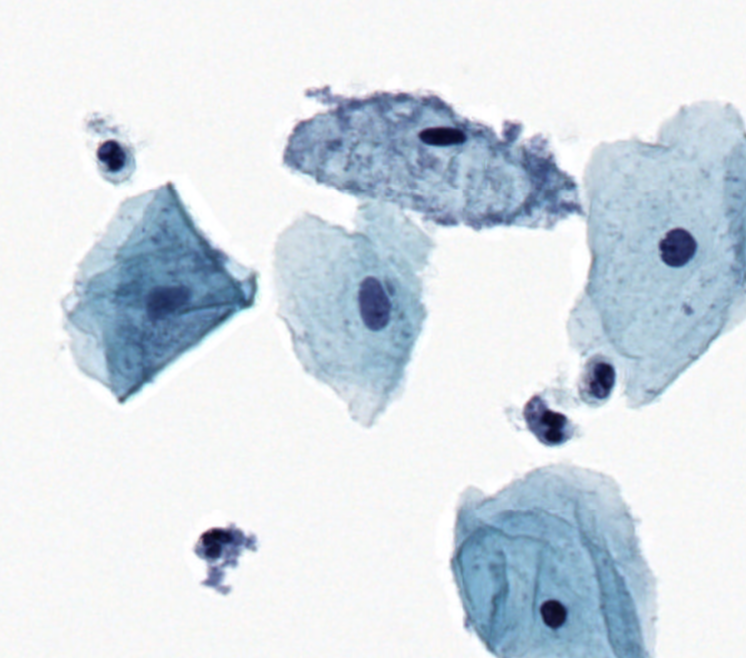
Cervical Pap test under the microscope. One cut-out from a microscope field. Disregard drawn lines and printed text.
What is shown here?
Intermediate squamous cell(s).